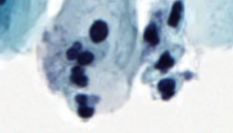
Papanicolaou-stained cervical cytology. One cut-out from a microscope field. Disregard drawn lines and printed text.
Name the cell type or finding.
Polymorphonuclear neutrophil(s).